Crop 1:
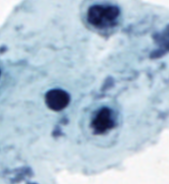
Pap test, light microscopy.
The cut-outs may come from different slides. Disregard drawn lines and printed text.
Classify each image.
The finding here is superficial squamous cell(s).
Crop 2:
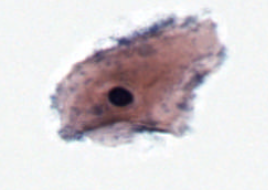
Interpretation: Gardnerella vaginalis.